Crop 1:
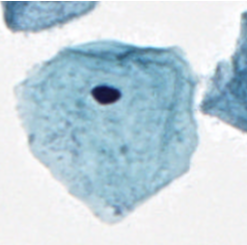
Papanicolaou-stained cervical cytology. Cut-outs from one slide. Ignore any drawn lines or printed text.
Seen here: superficial squamous cell(s) (category: normal cellular component).
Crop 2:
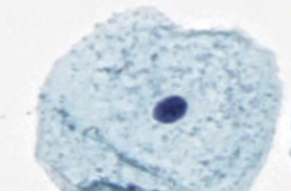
This shows intermediate squamous cell(s).